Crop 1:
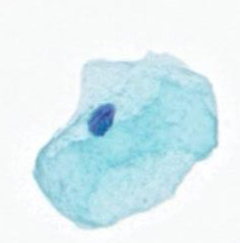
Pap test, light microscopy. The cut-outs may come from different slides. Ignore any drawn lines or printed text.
{"finding": "intermediate squamous cell(s)", "category": "normal cellular component"}
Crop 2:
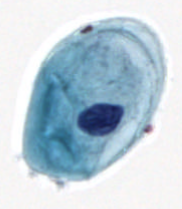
{"finding": "intermediate squamous cell(s)", "category": "normal cellular component"}
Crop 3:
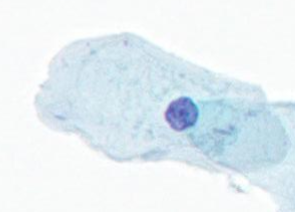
{"finding": "intermediate squamous cell(s)", "category": "normal cellular component"}
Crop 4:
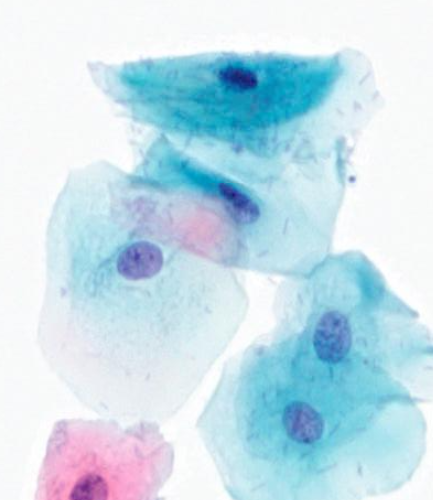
{"finding": "intermediate squamous cell(s)", "category": "normal cellular component"}
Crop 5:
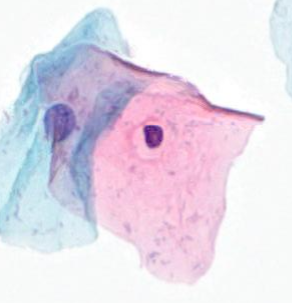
{"finding": "superficial squamous cell(s)", "category": "normal cellular component"}
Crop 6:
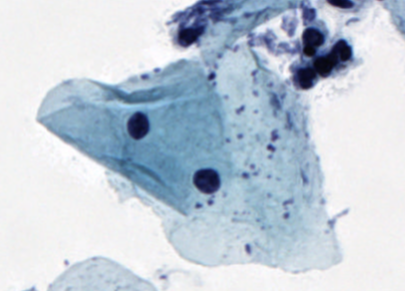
{"finding": "superficial squamous cell(s)", "category": "normal cellular component"}
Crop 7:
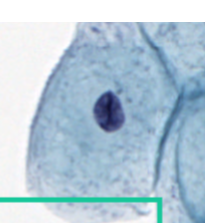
{"finding": "intermediate squamous cell(s)", "category": "normal cellular component"}
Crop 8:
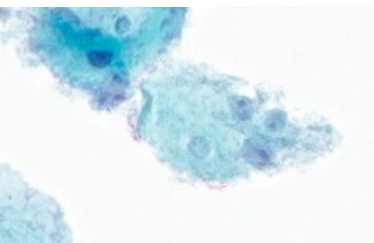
{"finding": "Trichomonas vaginalis", "category": "organism"}